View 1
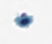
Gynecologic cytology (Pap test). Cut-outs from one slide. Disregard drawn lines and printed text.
Finding: squamous metaplasia
Category: non-neoplastic finding
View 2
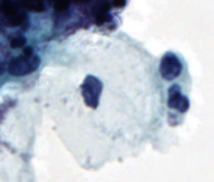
Finding: intermediate squamous cell(s)
Category: normal cellular component